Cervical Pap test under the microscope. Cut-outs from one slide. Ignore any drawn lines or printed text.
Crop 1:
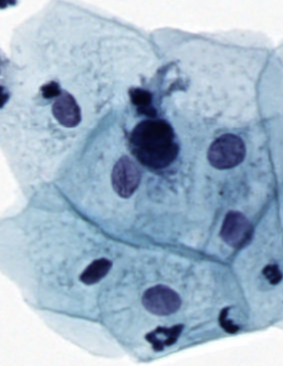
Finding: intermediate squamous cell(s)
Category: normal cellular component
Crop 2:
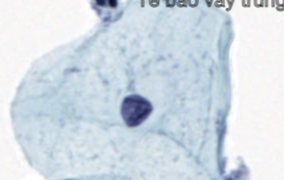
Finding: intermediate squamous cell(s)
Category: normal cellular component
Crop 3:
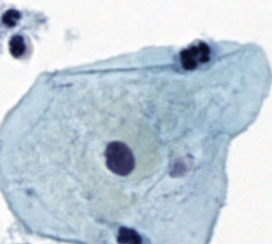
Finding: intermediate squamous cell(s)
Category: normal cellular component
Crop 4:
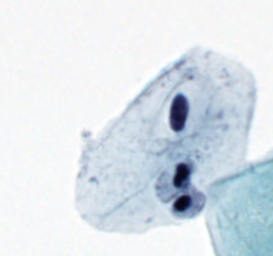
Finding: superficial squamous cell(s)
Category: normal cellular component